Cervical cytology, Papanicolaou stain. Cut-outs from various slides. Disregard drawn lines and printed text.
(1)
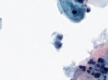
{"finding": "Trichomonas vaginalis", "category": "organism"}
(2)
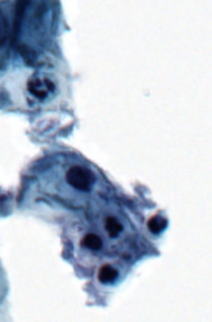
{"finding": "neutrophil(s)"}
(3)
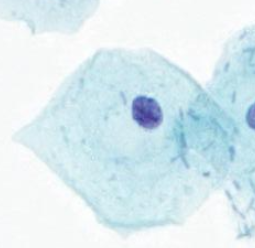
{"finding": "superficial squamous cell(s)", "category": "normal cellular component"}
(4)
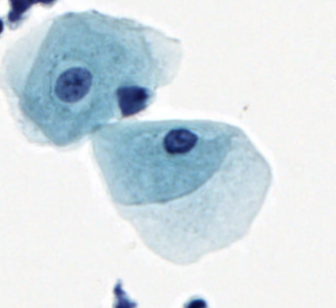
{"finding": "intermediate squamous cell(s)", "category": "normal cellular component"}
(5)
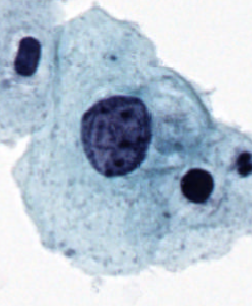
{"finding": "ASC-H", "category": "epithelial cell abnormality, squamous"}